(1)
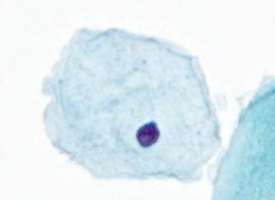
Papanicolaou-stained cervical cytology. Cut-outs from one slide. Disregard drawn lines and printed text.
Interpretation: superficial squamous cell(s).
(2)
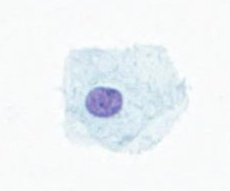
Intermediate squamous cell(s).
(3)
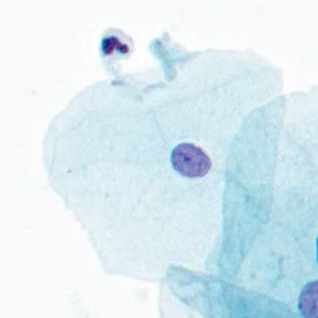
Seen here: intermediate squamous cell(s) (category: normal cellular component).
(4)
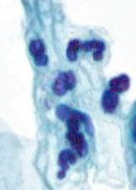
Read as neutrophil(s).
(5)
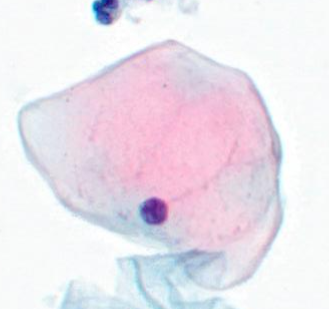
Superficial squamous cell(s).
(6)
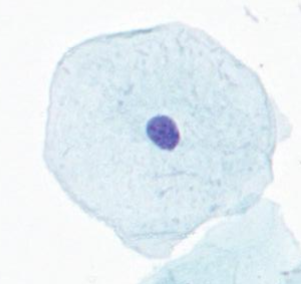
Interpretation: intermediate squamous cell(s).